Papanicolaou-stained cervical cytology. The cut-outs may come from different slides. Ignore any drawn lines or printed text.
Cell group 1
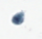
{"finding": "Trichomonas vaginalis", "category": "organism"}
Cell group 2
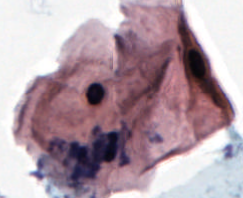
{"finding": "superficial squamous cell(s)", "category": "normal cellular component"}
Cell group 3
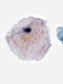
{"finding": "superficial squamous cell(s)", "category": "normal cellular component"}